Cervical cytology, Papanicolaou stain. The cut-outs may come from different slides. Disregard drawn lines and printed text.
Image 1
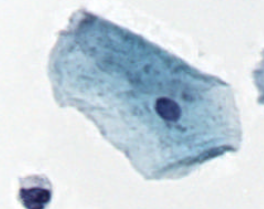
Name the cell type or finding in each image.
This shows intermediate squamous cell(s).
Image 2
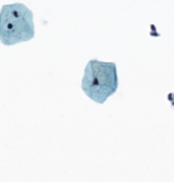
Intermediate squamous cell(s).
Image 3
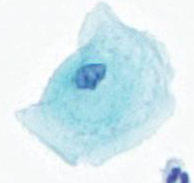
The finding here is intermediate squamous cell(s).
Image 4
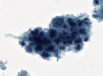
HSIL. Category: epithelial cell abnormality, squamous.
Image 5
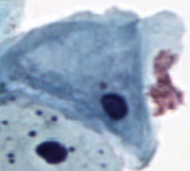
Interpretation: intermediate squamous cell(s).
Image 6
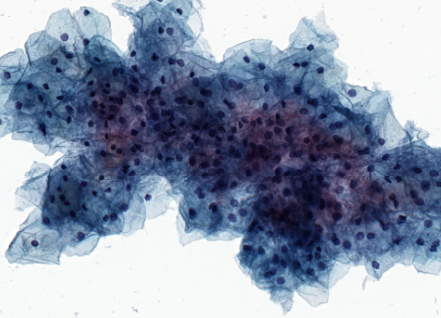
This shows superficial squamous cell(s).
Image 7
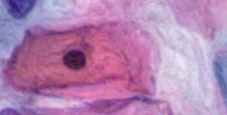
Atypical squamous cells of undetermined significance (ASC-US). Category: epithelial cell abnormality, squamous.
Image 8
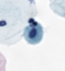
Interpretation: parabasal cell(s).